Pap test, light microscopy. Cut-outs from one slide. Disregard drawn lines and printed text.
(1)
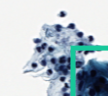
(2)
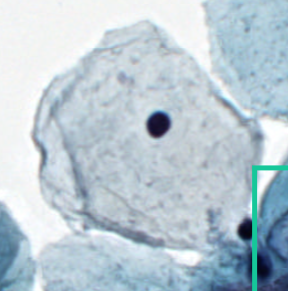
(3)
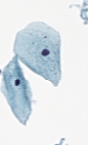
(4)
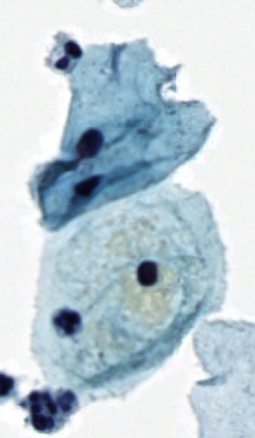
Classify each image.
Image 1: polymorphonuclear neutrophil(s)
Image 2: intermediate squamous cell(s)
Image 3: intermediate squamous cell(s)
Image 4: intermediate squamous cell(s)